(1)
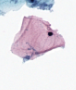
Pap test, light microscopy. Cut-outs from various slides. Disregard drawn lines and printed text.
{"finding": "superficial squamous cell(s)", "category": "normal cellular component"}
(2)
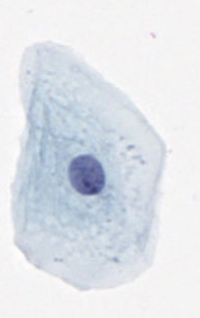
{"finding": "intermediate squamous cell(s)", "category": "normal cellular component"}
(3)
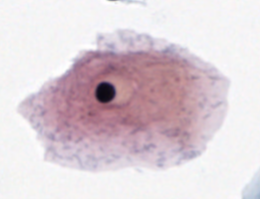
{"finding": "superficial squamous cell(s)", "category": "normal cellular component"}
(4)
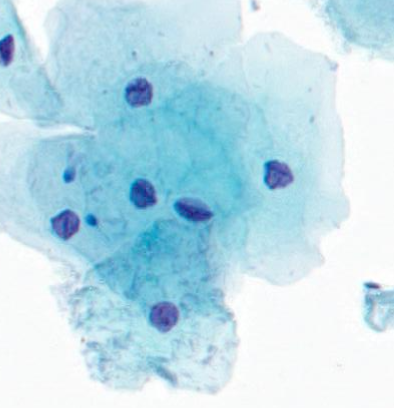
{"finding": "intermediate squamous cell(s)", "category": "normal cellular component"}